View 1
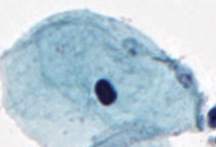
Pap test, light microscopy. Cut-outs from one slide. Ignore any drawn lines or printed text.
Read as intermediate squamous cell(s).
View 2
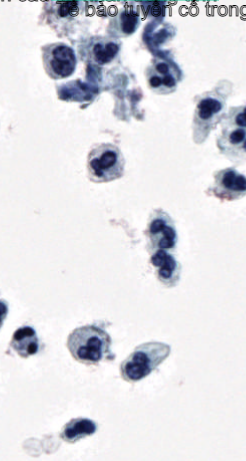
Read as polymorphonuclear neutrophil(s).
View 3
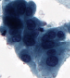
ASC-US.
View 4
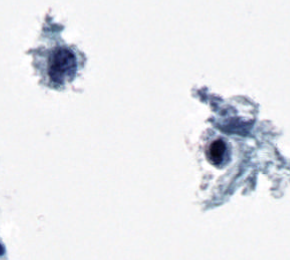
Interpretation: polymorphonuclear neutrophil(s).
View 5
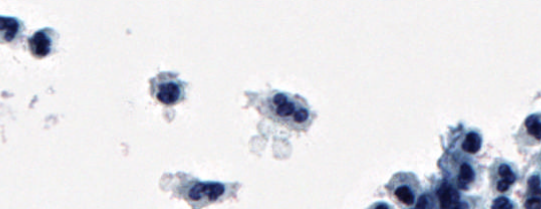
This shows polymorphonuclear neutrophil(s).